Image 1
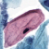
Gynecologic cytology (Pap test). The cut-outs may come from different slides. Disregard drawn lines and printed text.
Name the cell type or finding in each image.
Seen here: superficial squamous cell(s) (category: normal cellular component).
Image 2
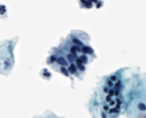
Endocervical cell(s). Category: normal cellular component.
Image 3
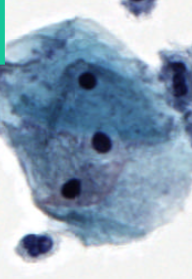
Seen here: superficial squamous cell(s) (category: normal cellular component).
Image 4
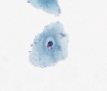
Read as squamous cell(s) with a perinuclear halo.
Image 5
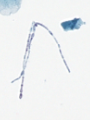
Interpretation: fungal organisms morphologically consistent with Candida spp.